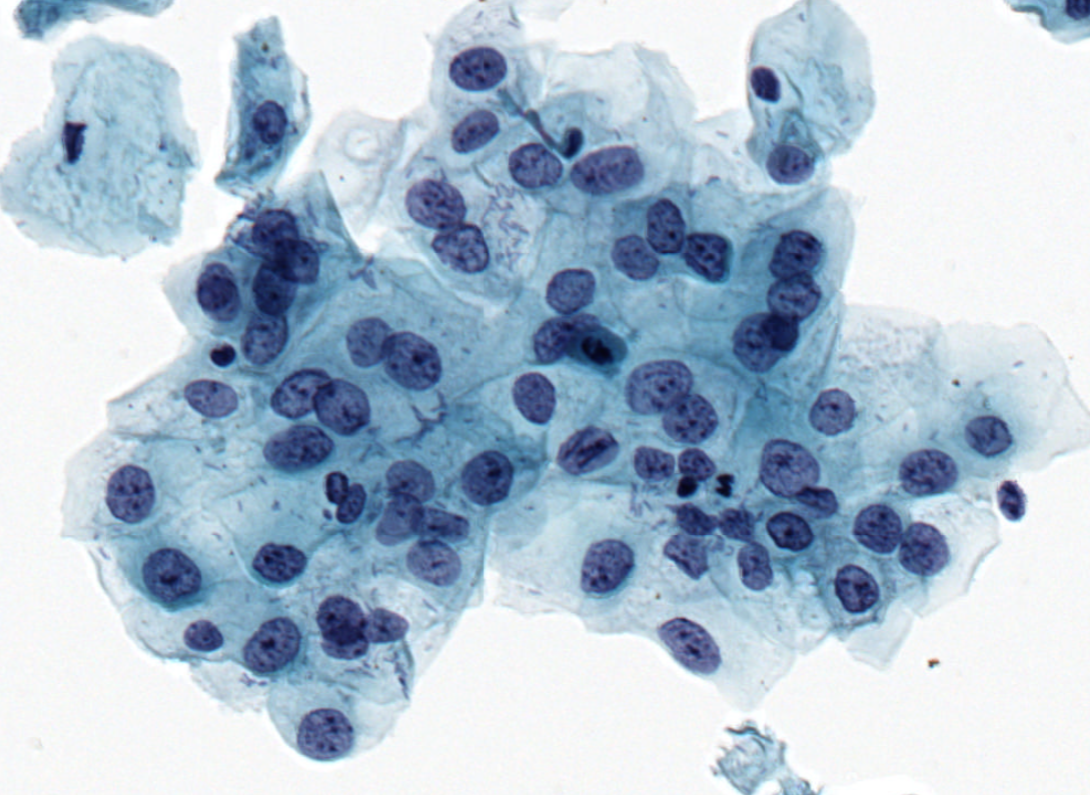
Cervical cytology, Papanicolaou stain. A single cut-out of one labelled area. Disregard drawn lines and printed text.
Finding: low-grade squamous intraepithelial lesion (LSIL)
Category: epithelial cell abnormality, squamous